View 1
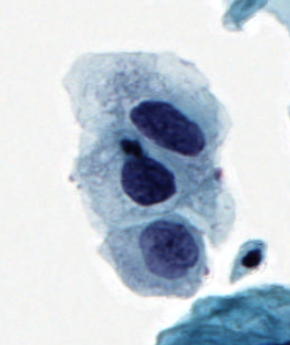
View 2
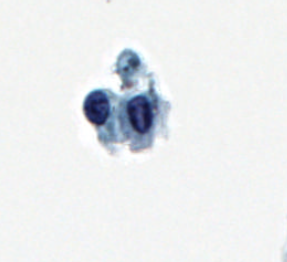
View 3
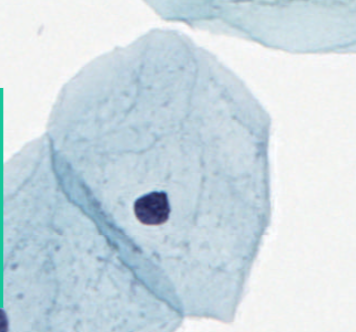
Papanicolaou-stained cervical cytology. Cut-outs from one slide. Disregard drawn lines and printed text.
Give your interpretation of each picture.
View 1: ASC-H
View 2: histiocyte(s)
View 3: intermediate squamous cell(s)